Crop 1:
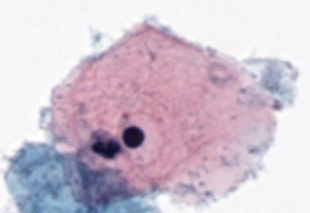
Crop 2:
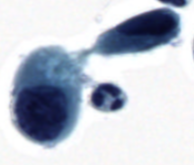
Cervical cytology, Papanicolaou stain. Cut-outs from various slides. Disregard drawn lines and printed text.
{"crop_1": "superficial squamous cell(s)", "crop_2": "HSIL"}